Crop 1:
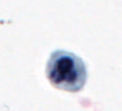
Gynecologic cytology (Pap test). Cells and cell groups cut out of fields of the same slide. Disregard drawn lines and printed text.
Read as neutrophil(s).
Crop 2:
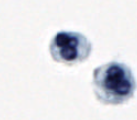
This shows neutrophil(s).
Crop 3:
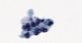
Neutrophil(s).
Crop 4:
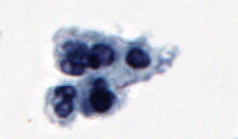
The finding here is neutrophil(s).